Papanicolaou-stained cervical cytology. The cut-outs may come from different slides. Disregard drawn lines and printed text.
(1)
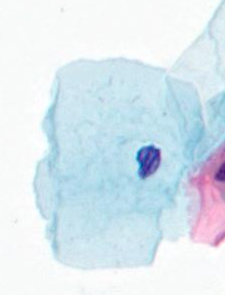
Seen here: intermediate squamous cell(s) (category: normal cellular component).
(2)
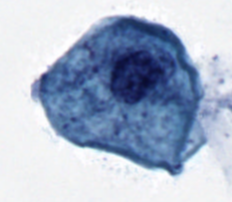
The finding here is atypical squamous cells of undetermined significance (ASC-US).
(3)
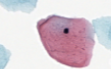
Superficial squamous cell(s).
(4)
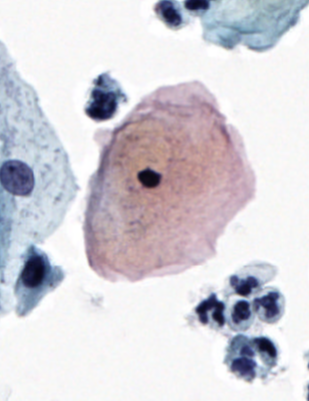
The finding here is superficial squamous cell(s).
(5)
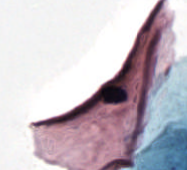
Read as superficial squamous cell(s).
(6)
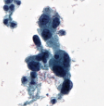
HSIL.